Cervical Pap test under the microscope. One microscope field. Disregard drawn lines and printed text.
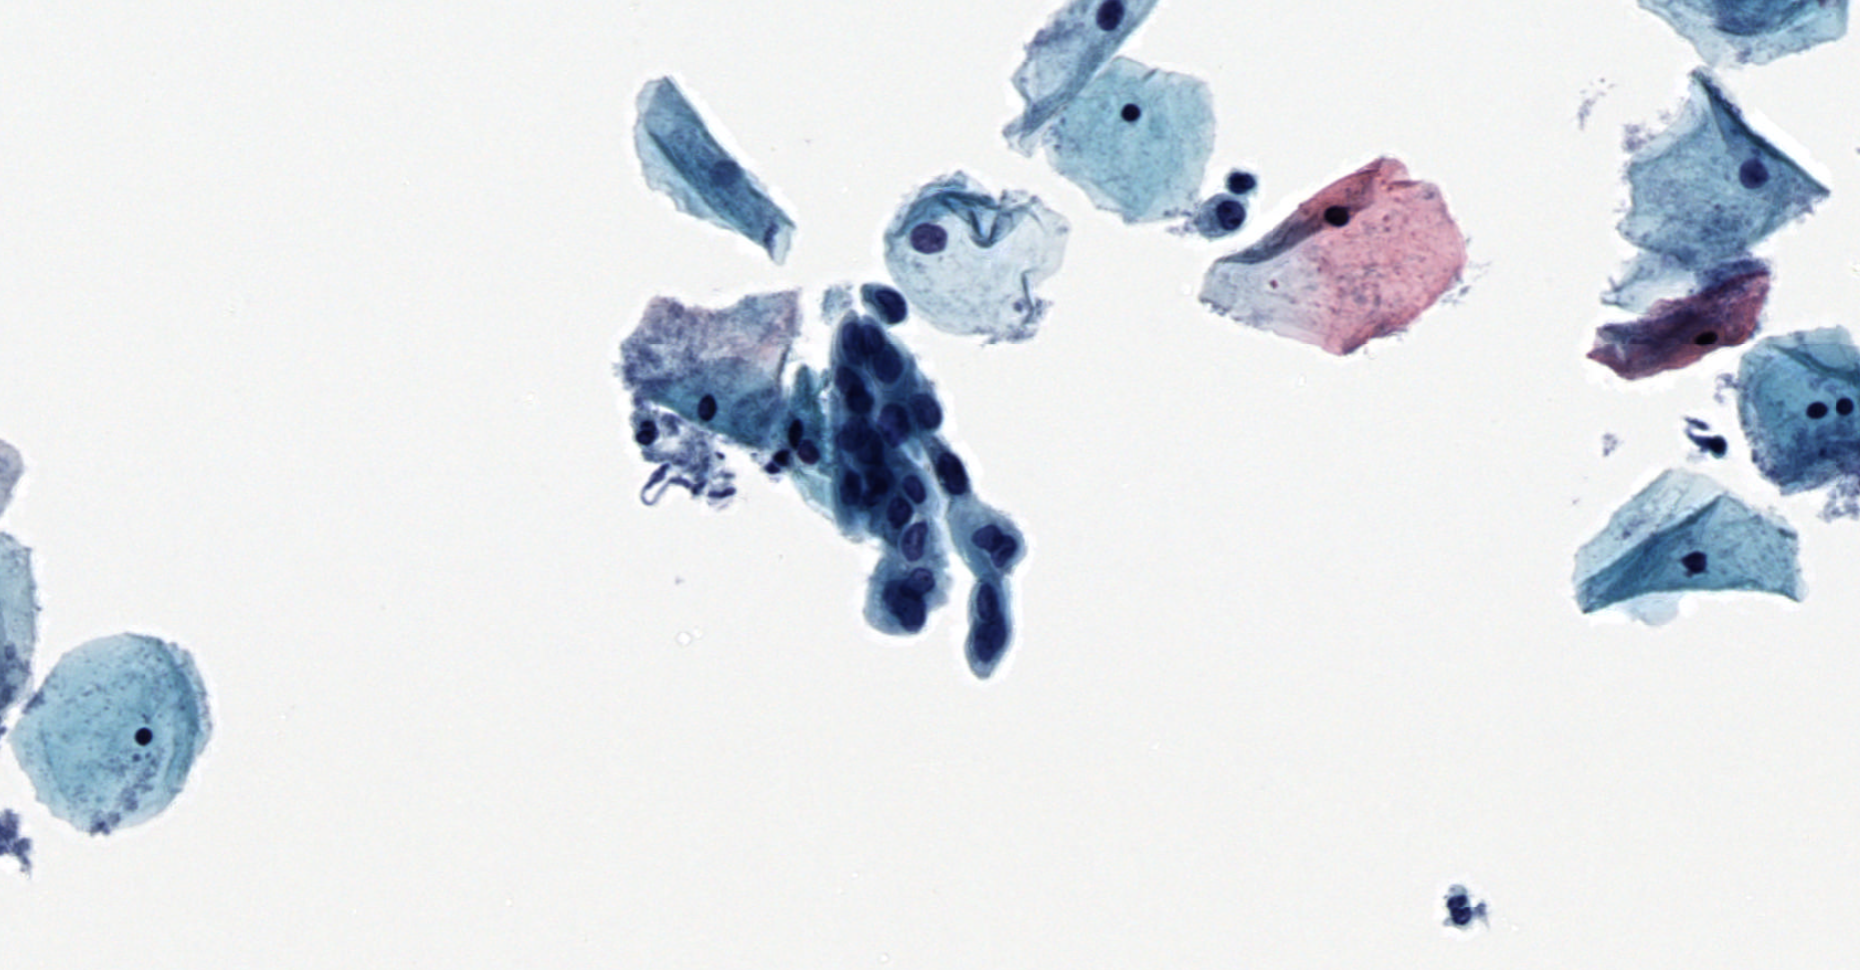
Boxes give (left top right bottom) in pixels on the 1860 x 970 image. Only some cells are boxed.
1. Superficial squamous cell(s): (46 623 236 846)
2. Gardnerella vaginalis: (570 271 798 461)
3. High-grade squamous intraepithelial lesion (HSIL): (758 284 1045 697)
4. Intermediate squamous cell(s): (863 151 1104 376)
5. Superficial squamous cell(s): (1023 0 1254 214)
6. Superficial squamous cell(s): (1233 153 1501 395)
7. Superficial squamous cell(s): (1571 450 1827 647)
8. Superficial squamous cell(s): (1615 87 1858 448)